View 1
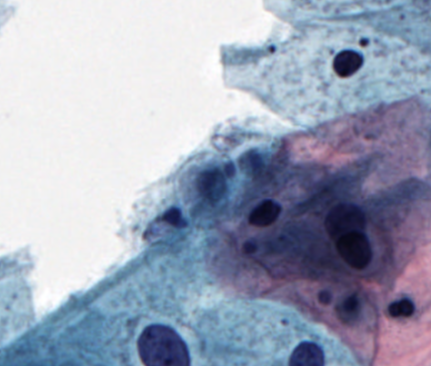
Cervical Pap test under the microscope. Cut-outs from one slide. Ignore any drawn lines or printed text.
Finding: Trichomonas vaginalis
Category: organism
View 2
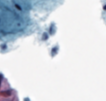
Finding: Trichomonas vaginalis
Category: organism
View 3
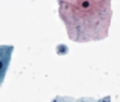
Finding: Trichomonas vaginalis
Category: organism
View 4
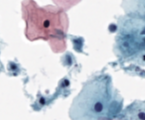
Finding: Trichomonas vaginalis
Category: organism
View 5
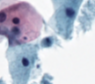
Finding: Trichomonas vaginalis
Category: organism